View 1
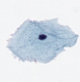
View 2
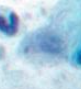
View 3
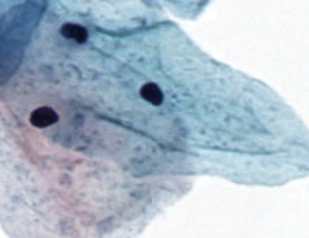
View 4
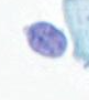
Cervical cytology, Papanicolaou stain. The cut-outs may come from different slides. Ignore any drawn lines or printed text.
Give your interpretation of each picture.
View 1: intermediate squamous cell(s)
View 2: Trichomonas vaginalis
View 3: superficial squamous cell(s)
View 4: lymphocyte(s)